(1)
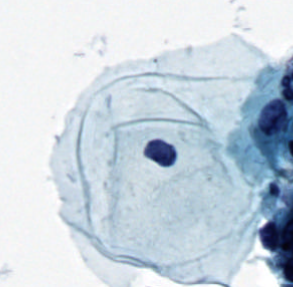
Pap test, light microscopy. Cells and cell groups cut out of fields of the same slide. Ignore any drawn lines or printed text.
{"finding": "intermediate squamous cell(s)", "category": "normal cellular component"}
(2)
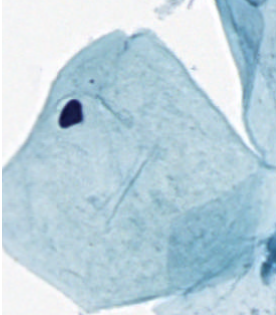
{"finding": "superficial squamous cell(s)", "category": "normal cellular component"}
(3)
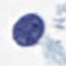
{"finding": "lymphocyte(s)"}
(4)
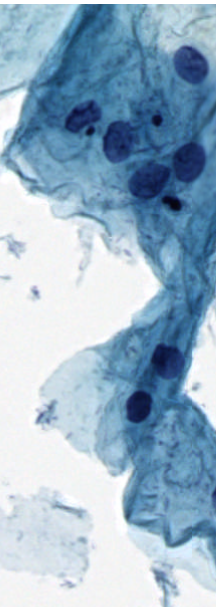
{"finding": "intermediate squamous cell(s)", "category": "normal cellular component"}
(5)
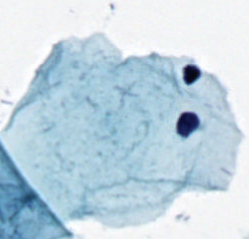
{"finding": "superficial squamous cell(s)", "category": "normal cellular component"}